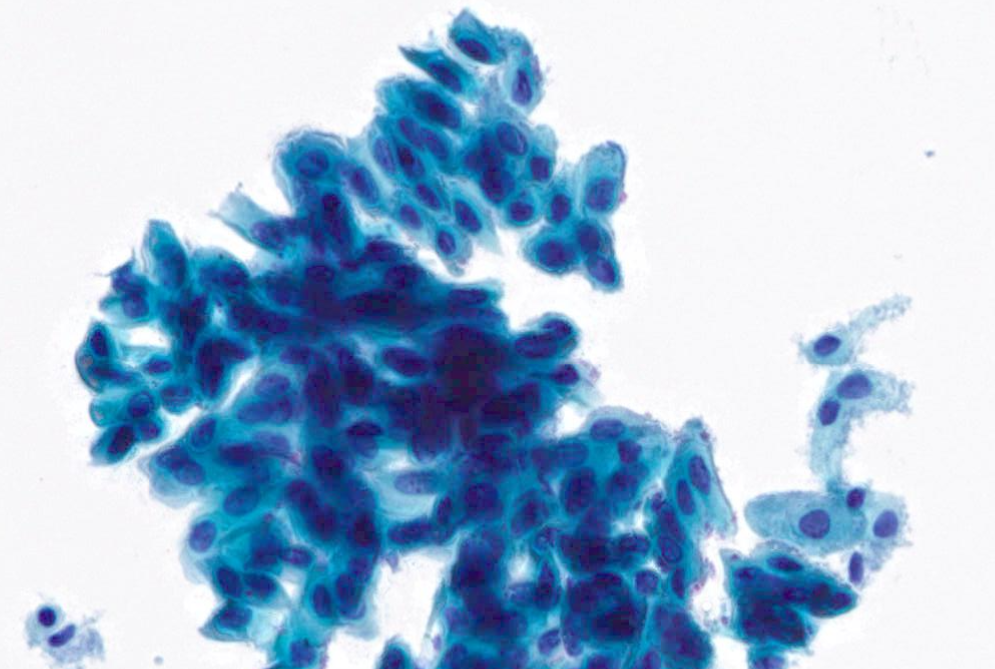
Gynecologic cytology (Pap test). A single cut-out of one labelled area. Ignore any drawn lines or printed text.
This shows parabasal cell(s).